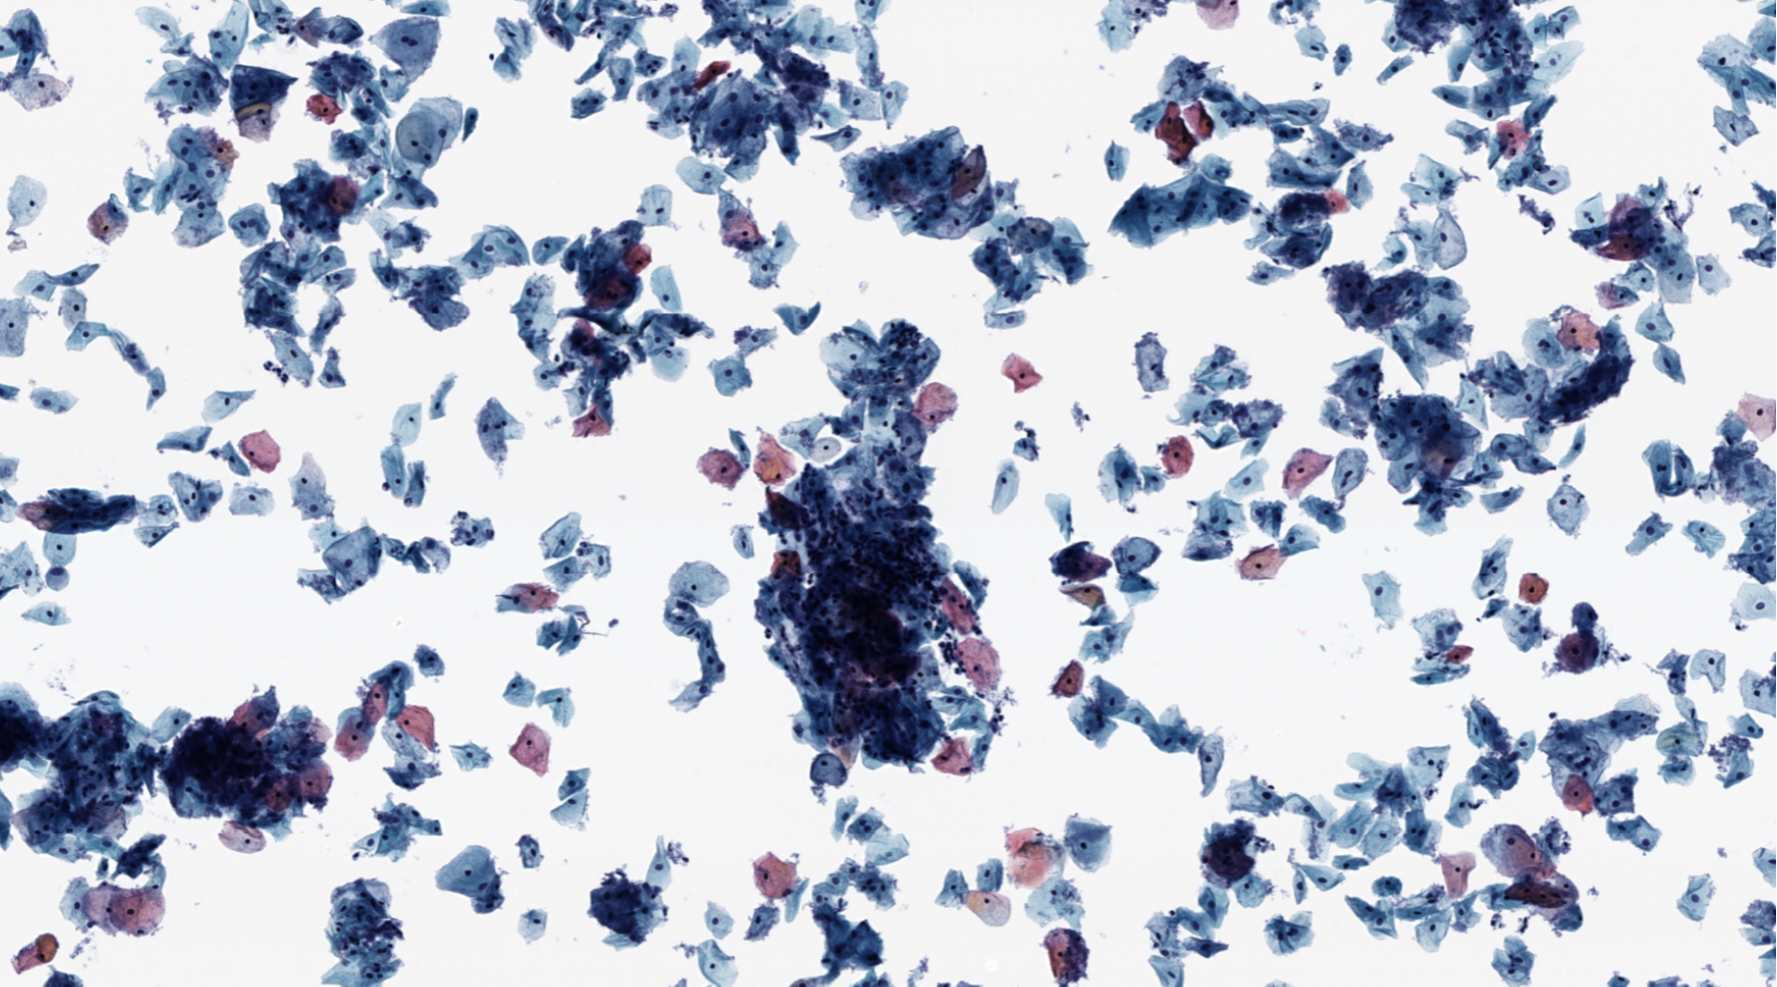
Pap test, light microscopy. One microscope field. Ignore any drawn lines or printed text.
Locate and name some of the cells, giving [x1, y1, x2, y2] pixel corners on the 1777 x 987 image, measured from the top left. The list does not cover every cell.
1. Gardnerella vaginalis (shift in flora suggestive of bacterial vaginosis): [231, 61, 305, 140]
2. Gardnerella vaginalis (shift in flora suggestive of bacterial vaginosis): [376, 258, 476, 340]
3. Gardnerella vaginalis (shift in flora suggestive of bacterial vaginosis): [581, 870, 674, 949]
4. Gardnerella vaginalis (shift in flora suggestive of bacterial vaginosis): [1256, 183, 1354, 280]
5. Gardnerella vaginalis (shift in flora suggestive of bacterial vaginosis): [1320, 257, 1447, 335]
6. Gardnerella vaginalis (shift in flora suggestive of bacterial vaginosis): [1549, 598, 1610, 686]